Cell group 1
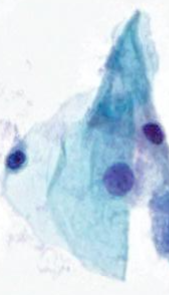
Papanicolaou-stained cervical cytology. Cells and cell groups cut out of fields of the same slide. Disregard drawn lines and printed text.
Interpretation: intermediate squamous cell(s).
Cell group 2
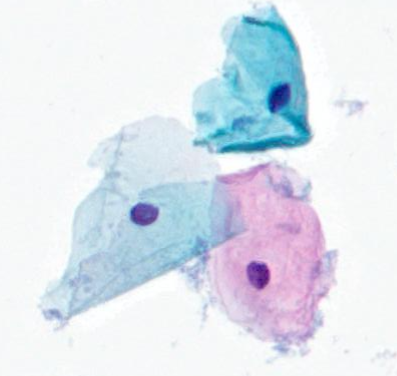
This shows superficial squamous cell(s).
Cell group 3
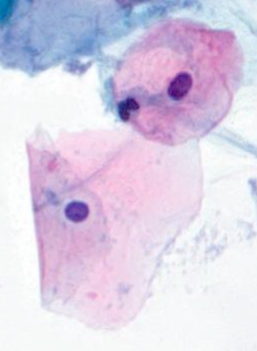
Read as superficial squamous cell(s).
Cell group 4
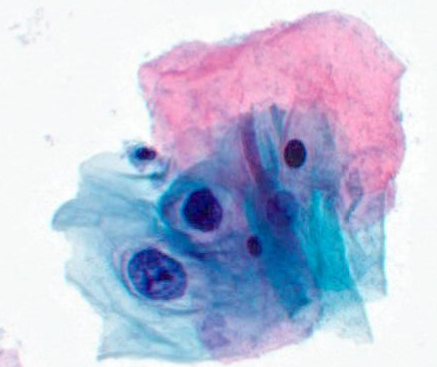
Read as LSIL.
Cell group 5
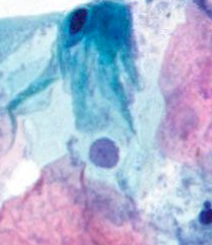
Interpretation: intermediate squamous cell(s).
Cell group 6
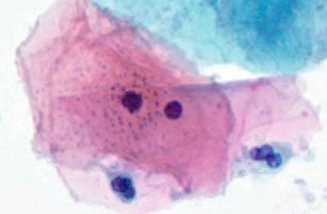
The finding here is superficial squamous cell(s).
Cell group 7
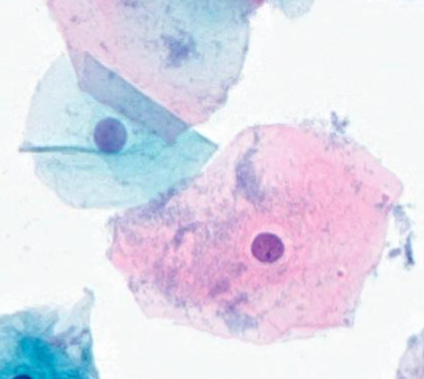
Superficial squamous cell(s).
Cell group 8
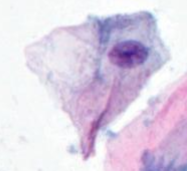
This shows intermediate squamous cell(s).